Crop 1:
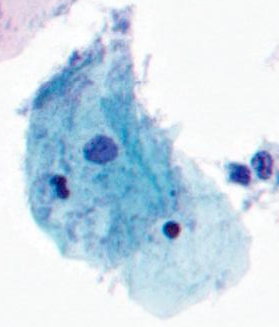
Papanicolaou-stained cervical cytology.
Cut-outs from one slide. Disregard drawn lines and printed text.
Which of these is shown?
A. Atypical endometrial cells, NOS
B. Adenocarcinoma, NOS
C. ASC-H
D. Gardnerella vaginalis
D. Gardnerella vaginalis
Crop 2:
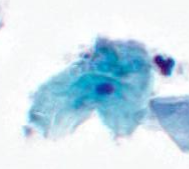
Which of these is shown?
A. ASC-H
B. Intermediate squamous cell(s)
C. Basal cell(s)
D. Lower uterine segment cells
B. Intermediate squamous cell(s)
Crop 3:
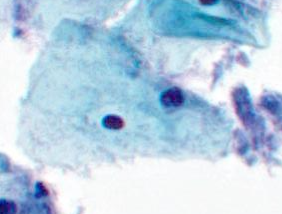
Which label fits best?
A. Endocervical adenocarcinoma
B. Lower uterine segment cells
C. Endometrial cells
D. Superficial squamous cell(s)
D. Superficial squamous cell(s)